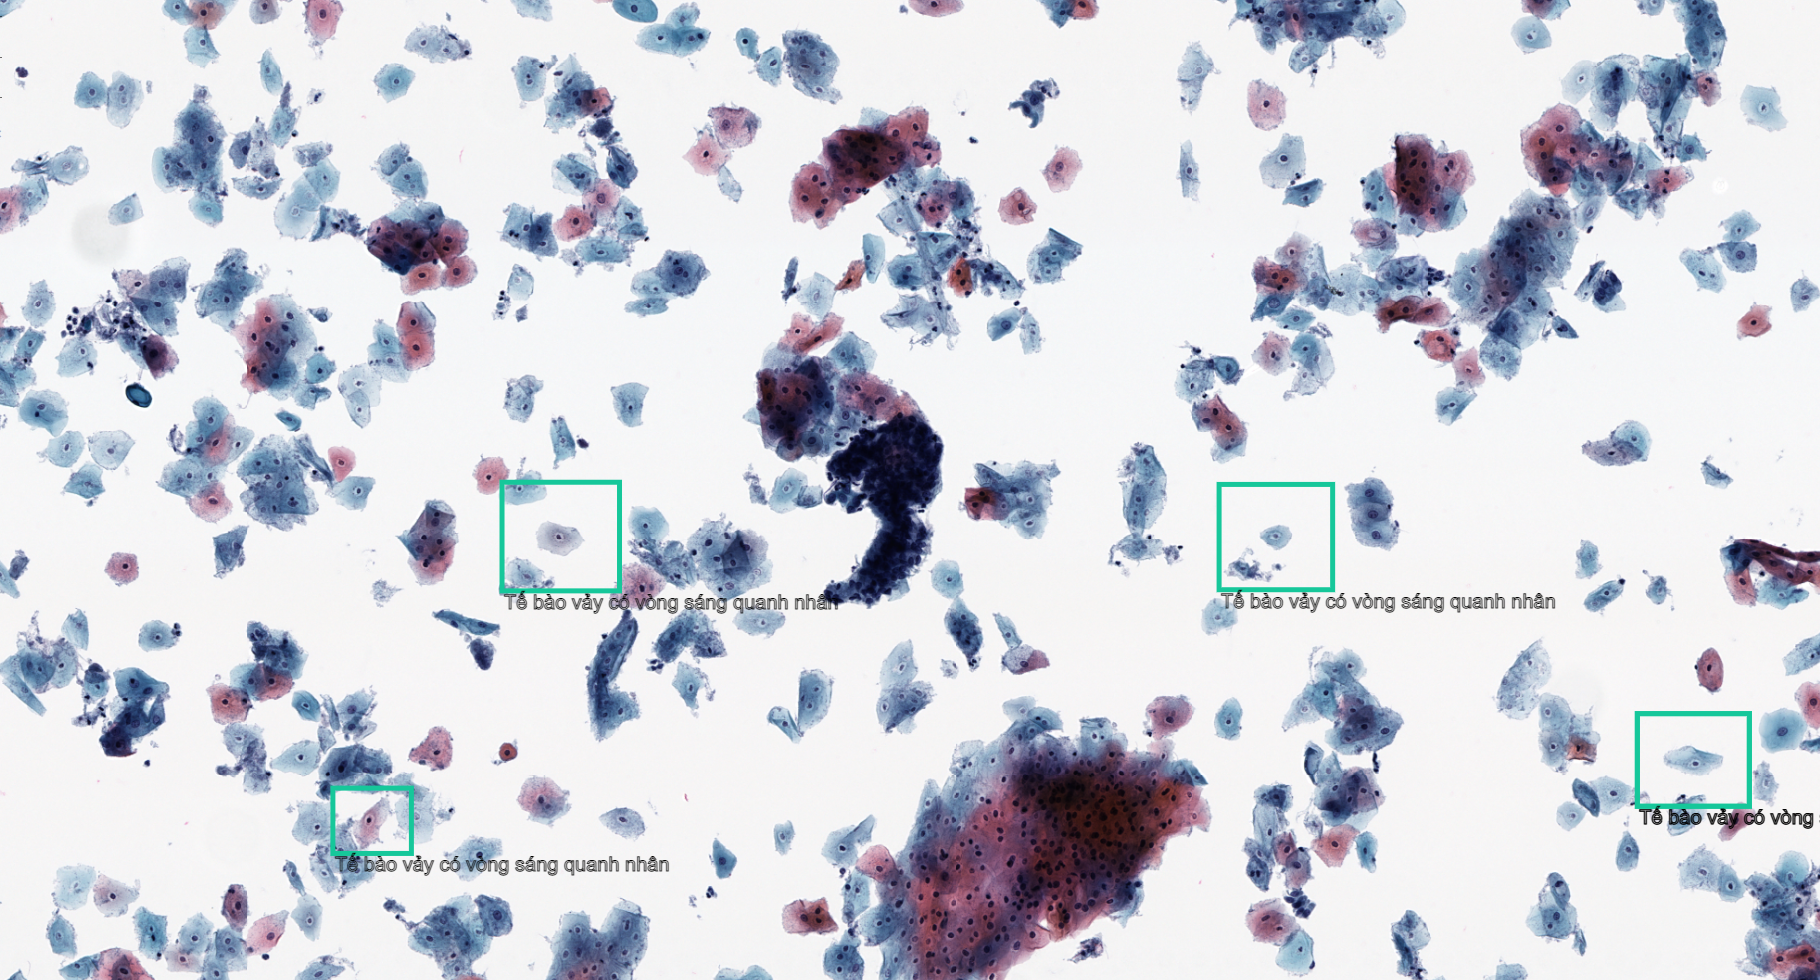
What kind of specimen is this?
Papanicolaou-stained cervical cytology.
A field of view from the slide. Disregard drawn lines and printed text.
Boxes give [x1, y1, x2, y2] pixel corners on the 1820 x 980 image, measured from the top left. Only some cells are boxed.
Squamous cell(s) with a perinuclear halo at [333, 788, 411, 853]
Squamous cell(s) with a perinuclear halo at [502, 482, 620, 591]
Endocervical glandular cell(s) at [769, 406, 1009, 627]
Squamous cell(s) with a perinuclear halo at [1219, 484, 1333, 590]
Squamous cell(s) with a perinuclear halo at [1637, 714, 1749, 806]